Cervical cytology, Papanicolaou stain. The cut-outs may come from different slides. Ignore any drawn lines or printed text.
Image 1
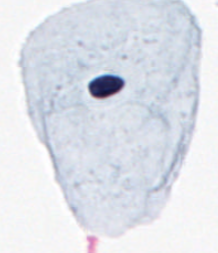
Read as superficial squamous cell(s).
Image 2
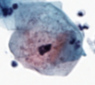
Atypical squamous cells of undetermined significance (ASC-US). Category: epithelial cell abnormality, squamous.
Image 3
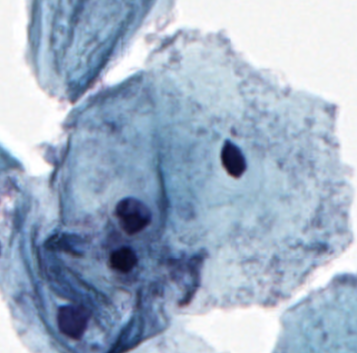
The finding here is intermediate squamous cell(s).
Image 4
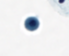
Read as basal cell(s).
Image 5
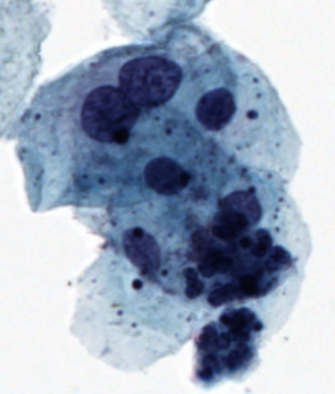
Seen here: atypical squamous cells of undetermined significance (ASC-US) (category: epithelial cell abnormality, squamous).